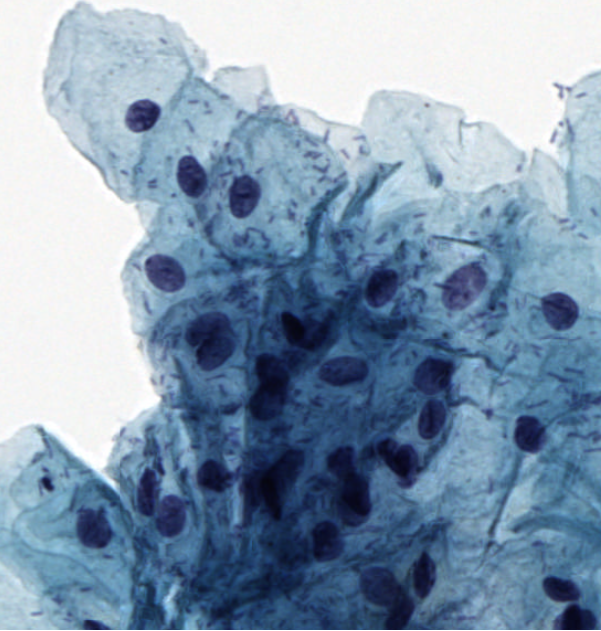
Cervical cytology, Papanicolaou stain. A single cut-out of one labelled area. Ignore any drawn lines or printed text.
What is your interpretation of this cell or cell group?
The finding here is intermediate squamous cell(s).